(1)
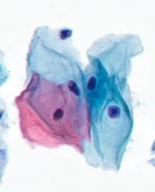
Cervical cytology, Papanicolaou stain.
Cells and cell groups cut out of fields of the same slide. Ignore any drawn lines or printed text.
Superficial squamous cell(s). Category: normal cellular component.
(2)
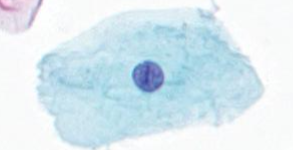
Intermediate squamous cell(s). Category: normal cellular component.
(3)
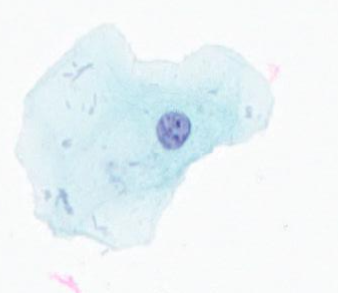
Read as intermediate squamous cell(s).
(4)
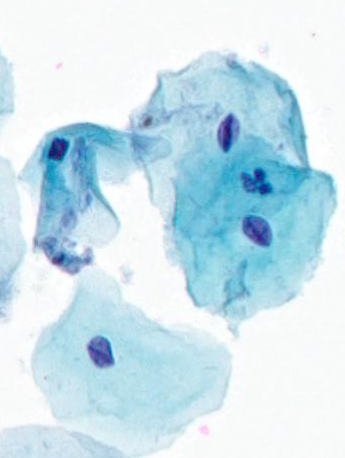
This shows intermediate squamous cell(s).